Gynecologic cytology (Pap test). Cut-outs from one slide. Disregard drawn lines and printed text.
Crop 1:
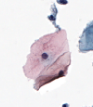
{"finding": "superficial squamous cell(s)", "category": "normal cellular component"}
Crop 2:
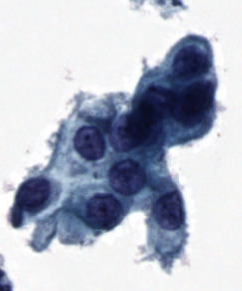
{"finding": "ASC-US", "category": "epithelial cell abnormality, squamous"}
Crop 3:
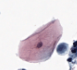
{"finding": "superficial squamous cell(s)", "category": "normal cellular component"}
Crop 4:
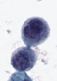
{"finding": "ASC-H", "category": "epithelial cell abnormality, squamous"}
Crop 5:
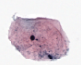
{"finding": "superficial squamous cell(s)", "category": "normal cellular component"}